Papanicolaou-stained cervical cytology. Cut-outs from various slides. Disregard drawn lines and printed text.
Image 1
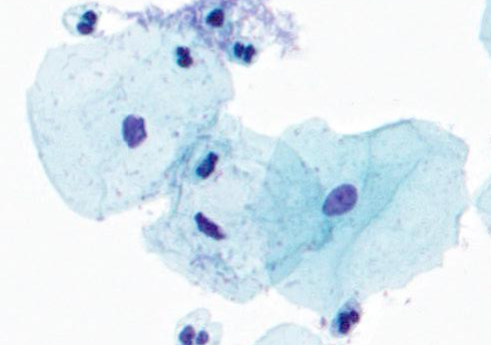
{"finding": "intermediate squamous cell(s)", "category": "normal cellular component"}
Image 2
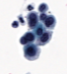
{"finding": "HSIL", "category": "epithelial cell abnormality, squamous"}
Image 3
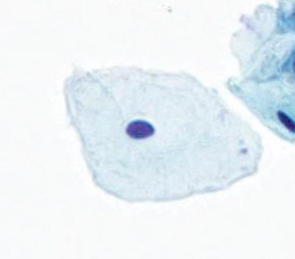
{"finding": "superficial squamous cell(s)", "category": "normal cellular component"}
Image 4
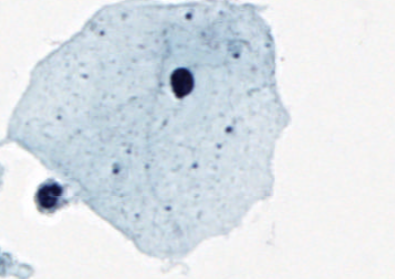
{"finding": "superficial squamous cell(s)", "category": "normal cellular component"}
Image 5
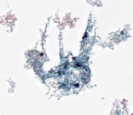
{"finding": "Candida spp.", "category": "organism"}
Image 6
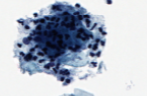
{"finding": "neutrophil(s)"}
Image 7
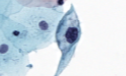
{"finding": "LSIL", "category": "epithelial cell abnormality, squamous"}
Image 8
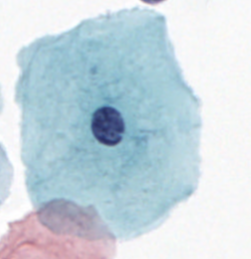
{"finding": "intermediate squamous cell(s)", "category": "normal cellular component"}